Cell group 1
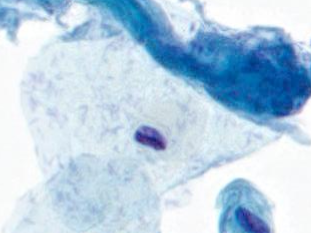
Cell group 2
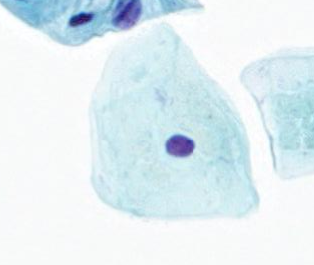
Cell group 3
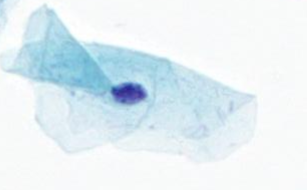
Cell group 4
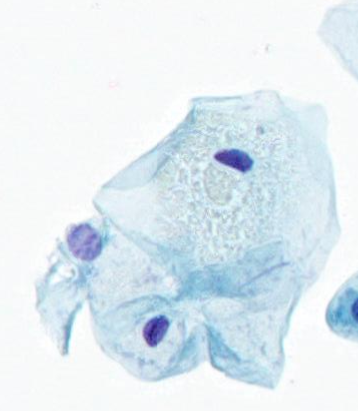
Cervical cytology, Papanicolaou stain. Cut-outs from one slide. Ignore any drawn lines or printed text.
Cell group 1: superficial squamous cell(s)
Cell group 2: ASC-US
Cell group 3: ASC-US
Cell group 4: ASC-US